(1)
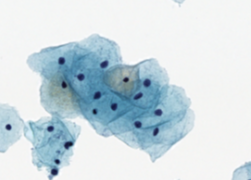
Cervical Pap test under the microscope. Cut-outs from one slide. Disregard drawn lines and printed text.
The finding here is intermediate squamous cell(s).
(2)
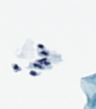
Neutrophil(s).
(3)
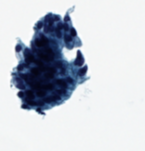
This shows endocervical glandular cell(s).